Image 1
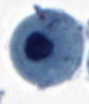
Papanicolaou-stained cervical cytology.
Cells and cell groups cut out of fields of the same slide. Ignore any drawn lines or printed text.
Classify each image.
Interpretation: parabasal cell(s).
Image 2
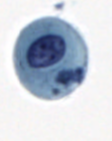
Parabasal cell(s). Category: normal cellular component.
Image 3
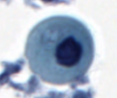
Seen here: parabasal cell(s) (category: normal cellular component).
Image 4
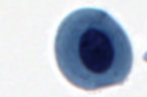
Read as parabasal cell(s).
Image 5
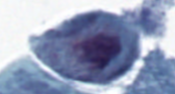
Squamous metaplasia. Category: non-neoplastic finding.
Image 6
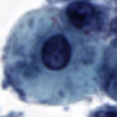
Seen here: parabasal cell(s) (category: normal cellular component).